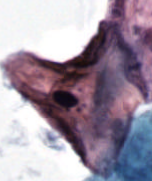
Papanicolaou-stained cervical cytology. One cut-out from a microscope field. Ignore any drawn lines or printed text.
Superficial squamous cell(s).